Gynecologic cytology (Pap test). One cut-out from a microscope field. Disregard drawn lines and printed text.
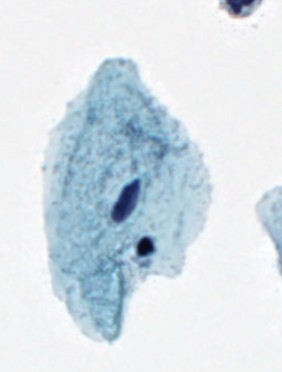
Superficial squamous cell(s). Category: normal cellular component.